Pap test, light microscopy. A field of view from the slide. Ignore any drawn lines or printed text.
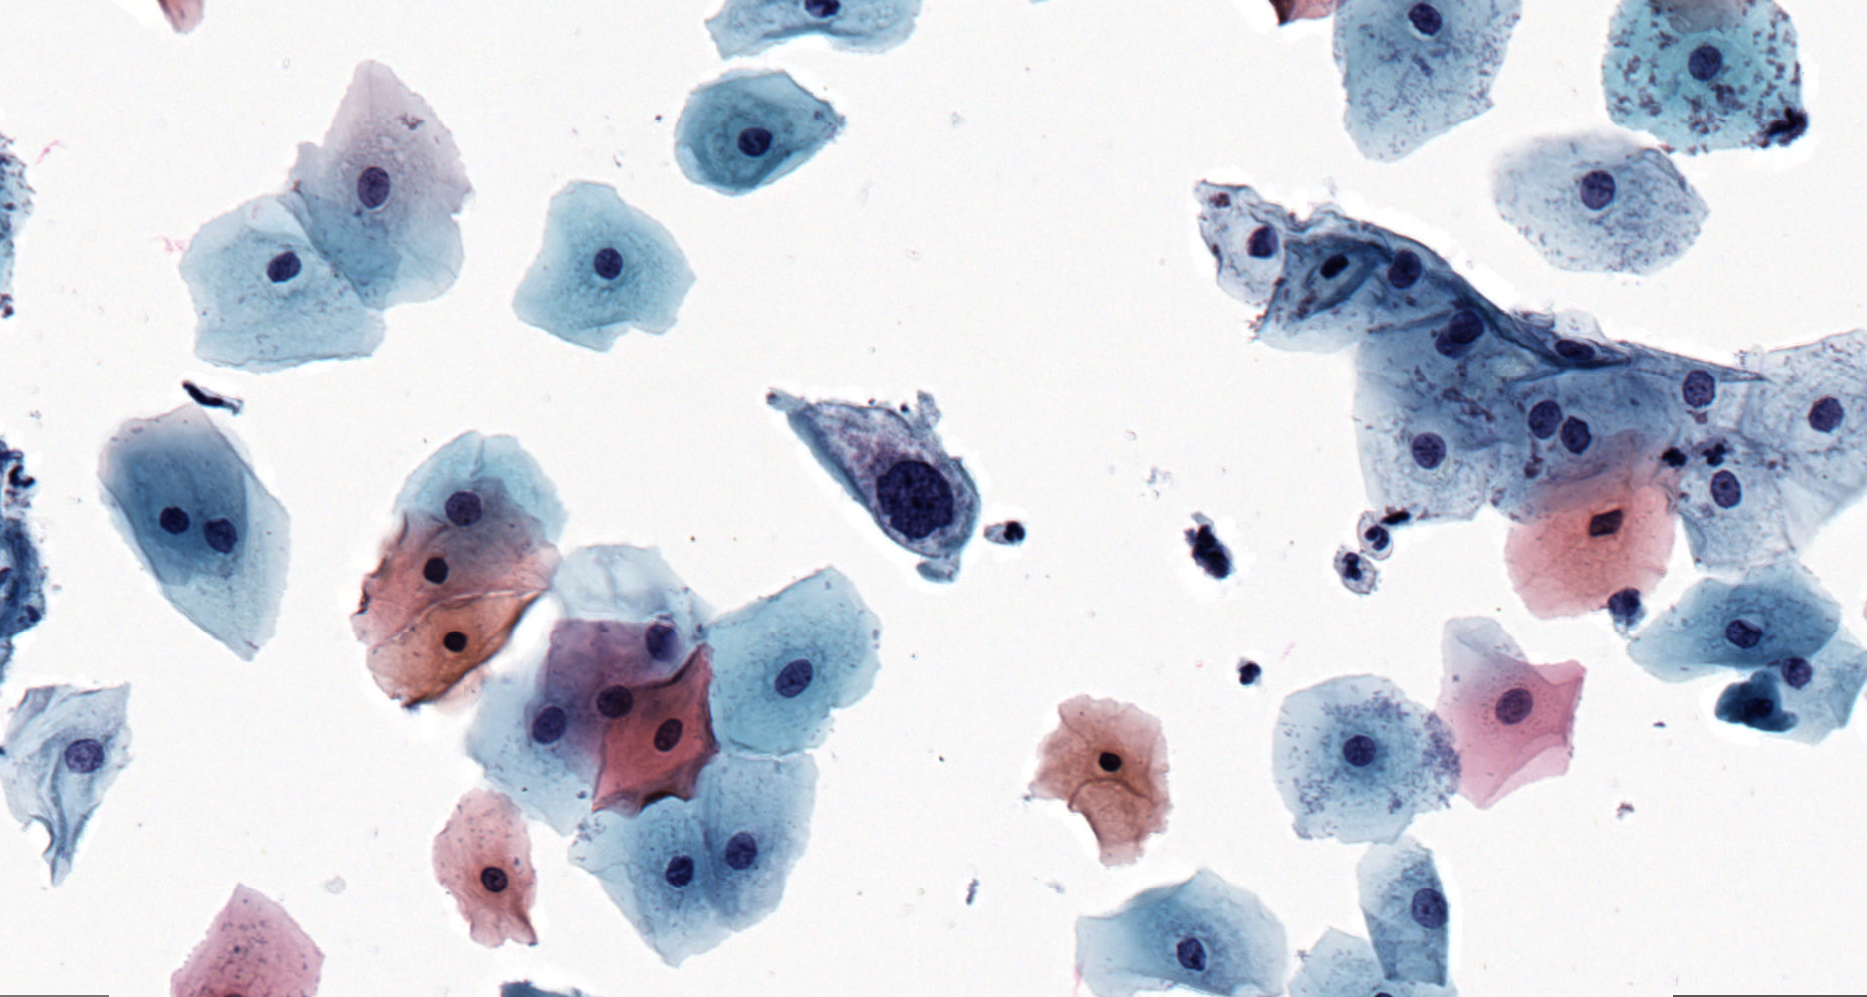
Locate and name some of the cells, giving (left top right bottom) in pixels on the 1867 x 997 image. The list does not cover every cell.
1. Superficial squamous cell(s): (326 498 594 715)
2. Superficial squamous cell(s): (385 748 571 966)
3. Intermediate squamous cell(s): (502 141 736 373)
4. Superficial squamous cell(s): (1013 664 1212 880)
5. Keratotic change: (1393 608 1611 825)